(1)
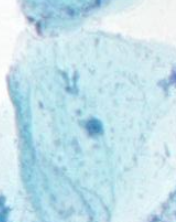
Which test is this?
Papanicolaou-stained cervical cytology.
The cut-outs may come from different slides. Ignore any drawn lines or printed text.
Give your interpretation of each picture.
This shows superficial squamous cell(s).
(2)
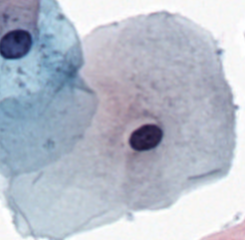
This shows intermediate squamous cell(s).